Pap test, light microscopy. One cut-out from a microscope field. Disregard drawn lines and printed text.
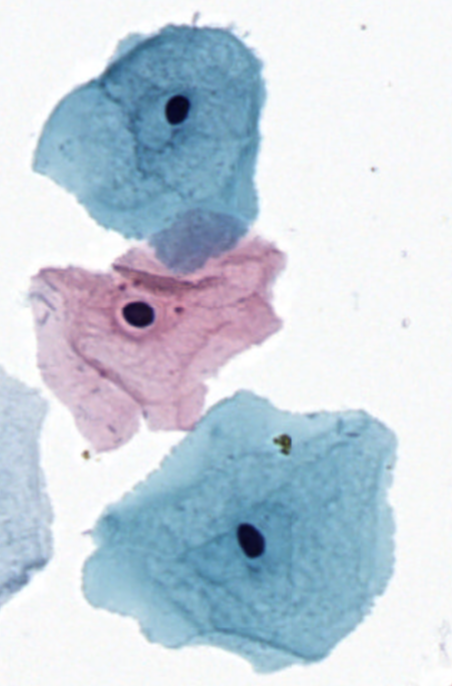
Finding: superficial squamous cell(s)
Category: normal cellular component